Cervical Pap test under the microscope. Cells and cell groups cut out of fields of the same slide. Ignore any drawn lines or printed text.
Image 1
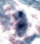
Seen here: squamous metaplasia (category: non-neoplastic finding).
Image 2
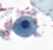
Read as basal cell(s).
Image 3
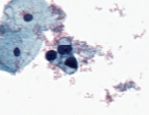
Endocervical adenocarcinoma. Category: epithelial cell abnormality, glandular.
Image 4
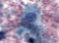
Squamous metaplasia. Category: non-neoplastic finding.
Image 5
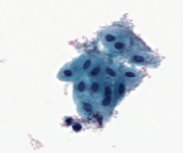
Seen here: squamous metaplasia (category: non-neoplastic finding).